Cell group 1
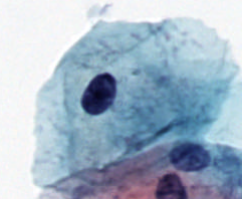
Cervical Pap test under the microscope.
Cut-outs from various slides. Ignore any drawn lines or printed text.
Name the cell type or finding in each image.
The finding here is intermediate squamous cell(s).
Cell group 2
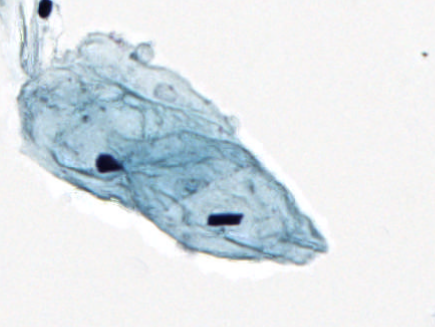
Read as intermediate squamous cell(s).
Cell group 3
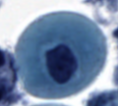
This shows parabasal cell(s).
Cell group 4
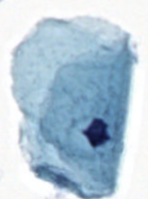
Read as superficial squamous cell(s).
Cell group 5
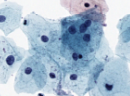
Interpretation: intermediate squamous cell(s).
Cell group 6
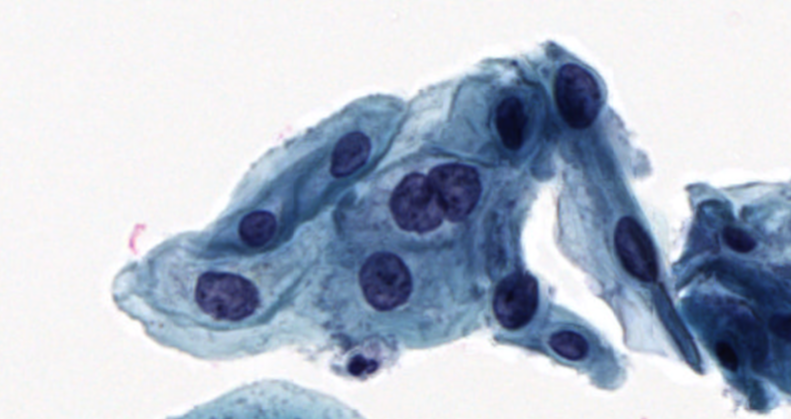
This shows LSIL.
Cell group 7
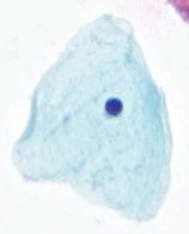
This shows superficial squamous cell(s).
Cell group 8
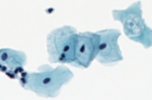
Seen here: intermediate squamous cell(s) (category: normal cellular component).